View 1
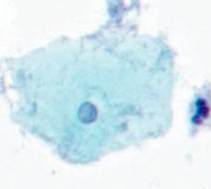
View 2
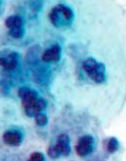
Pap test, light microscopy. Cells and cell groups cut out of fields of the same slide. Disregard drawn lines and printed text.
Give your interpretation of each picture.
View 1: intermediate squamous cell(s)
View 2: neutrophil(s)